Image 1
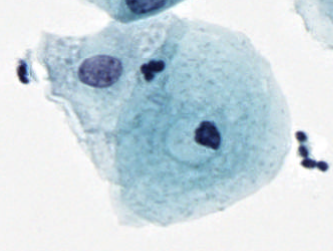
Cervical cytology, Papanicolaou stain.
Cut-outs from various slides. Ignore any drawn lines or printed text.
This shows intermediate squamous cell(s).
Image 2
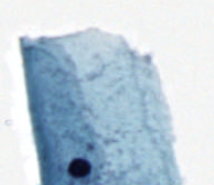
Interpretation: superficial squamous cell(s).
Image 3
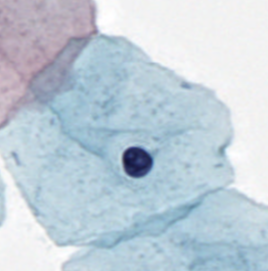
This shows intermediate squamous cell(s).
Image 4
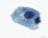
ASC-US.
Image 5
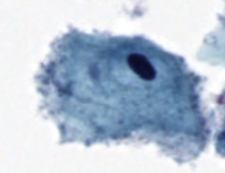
Interpretation: superficial squamous cell(s).